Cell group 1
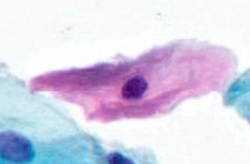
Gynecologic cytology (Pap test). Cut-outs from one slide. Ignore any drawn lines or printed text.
Seen here: superficial squamous cell(s) (category: normal cellular component).
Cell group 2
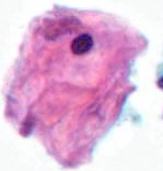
Interpretation: superficial squamous cell(s).
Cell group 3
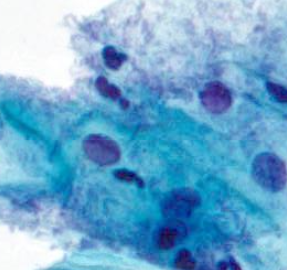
Interpretation: shift in flora suggestive of bacterial vaginosis.